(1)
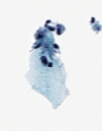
Gynecologic cytology (Pap test).
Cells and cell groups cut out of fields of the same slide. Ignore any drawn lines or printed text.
Finding: intermediate squamous cell(s)
Category: normal cellular component
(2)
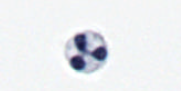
Finding: neutrophil(s)